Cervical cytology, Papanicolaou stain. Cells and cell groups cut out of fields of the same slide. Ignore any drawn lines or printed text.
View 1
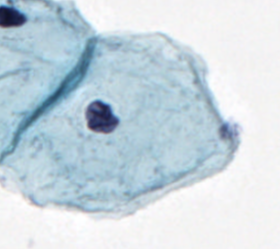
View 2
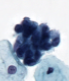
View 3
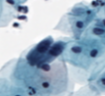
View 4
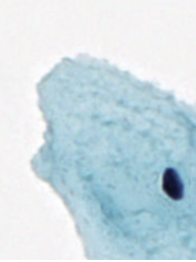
View 1: intermediate squamous cell(s)
View 2: endocervical glandular cell(s)
View 3: endocervical glandular cell(s)
View 4: superficial squamous cell(s)